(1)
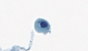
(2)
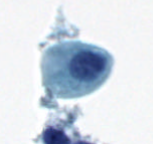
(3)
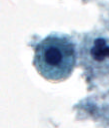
Cervical cytology, Papanicolaou stain.
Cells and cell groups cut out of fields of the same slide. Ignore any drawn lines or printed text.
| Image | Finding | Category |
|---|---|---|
| 1 | parabasal cell(s) | normal cellular component |
| 2 | parabasal cell(s) | normal cellular component |
| 3 | parabasal cell(s) | normal cellular component |